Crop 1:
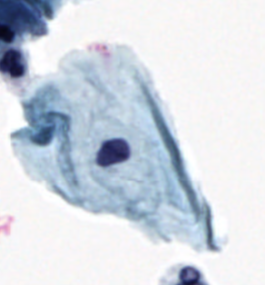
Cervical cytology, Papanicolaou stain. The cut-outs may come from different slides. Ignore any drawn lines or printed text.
{"finding": "intermediate squamous cell(s)", "category": "normal cellular component"}
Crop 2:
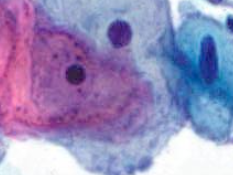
{"finding": "Gardnerella vaginalis", "category": "organism"}
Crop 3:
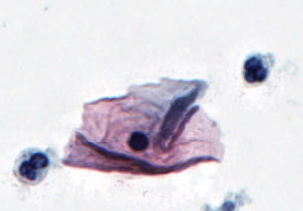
{"finding": "superficial squamous cell(s)", "category": "normal cellular component"}
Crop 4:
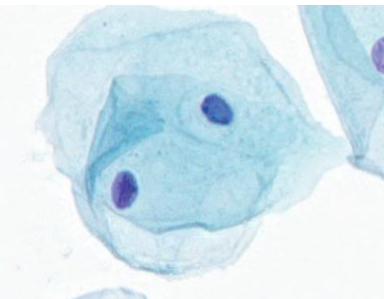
{"finding": "intermediate squamous cell(s)", "category": "normal cellular component"}
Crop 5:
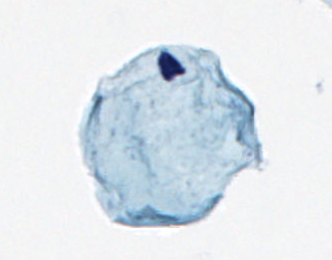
{"finding": "intermediate squamous cell(s)", "category": "normal cellular component"}